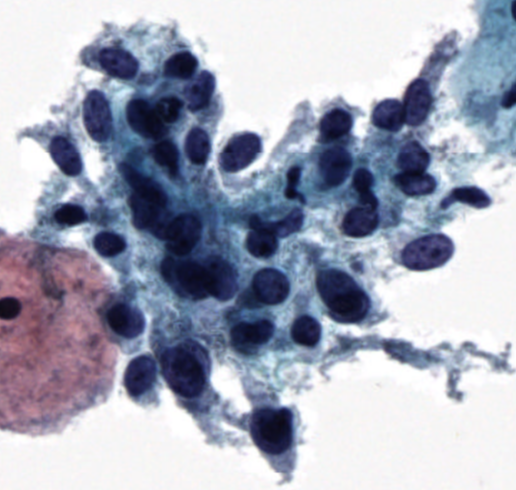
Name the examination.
Gynecologic cytology (Pap test).
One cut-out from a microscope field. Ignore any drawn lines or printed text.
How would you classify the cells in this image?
Atypical squamous cells, cannot exclude HSIL (ASC-H). Category: epithelial cell abnormality, squamous.